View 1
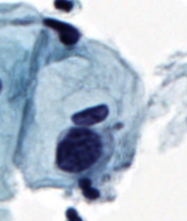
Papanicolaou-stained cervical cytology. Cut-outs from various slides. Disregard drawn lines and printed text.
HSIL. Category: epithelial cell abnormality, squamous.
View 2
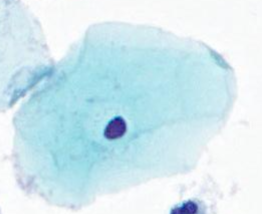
The finding here is superficial squamous cell(s).
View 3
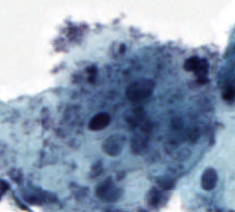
Trichomonas vaginalis. Category: organism.